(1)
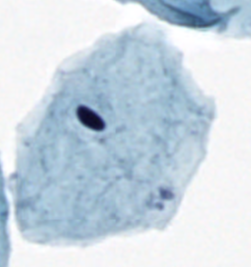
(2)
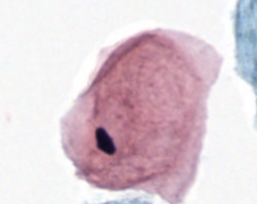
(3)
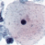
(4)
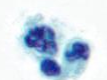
Cervical cytology, Papanicolaou stain.
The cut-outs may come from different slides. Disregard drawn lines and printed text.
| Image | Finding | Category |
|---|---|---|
| 1 | superficial squamous cell(s) | normal cellular component |
| 2 | superficial squamous cell(s) | normal cellular component |
| 3 | superficial squamous cell(s) | normal cellular component |
| 4 | polymorphonuclear neutrophil(s) | - |